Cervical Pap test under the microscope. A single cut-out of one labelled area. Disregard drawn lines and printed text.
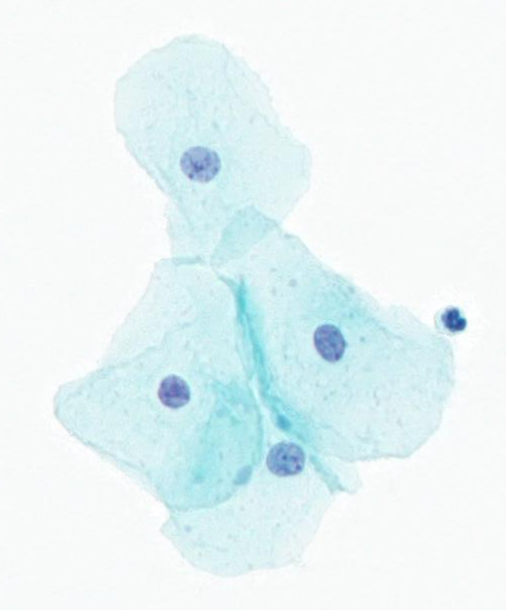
Intermediate squamous cell(s). Category: normal cellular component.